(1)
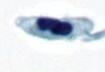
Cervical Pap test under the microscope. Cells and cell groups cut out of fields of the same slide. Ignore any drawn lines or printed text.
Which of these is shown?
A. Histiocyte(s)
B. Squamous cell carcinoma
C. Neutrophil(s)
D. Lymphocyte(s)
C. Neutrophil(s)
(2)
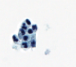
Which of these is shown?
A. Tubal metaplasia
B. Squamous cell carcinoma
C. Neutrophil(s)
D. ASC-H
C. Neutrophil(s)
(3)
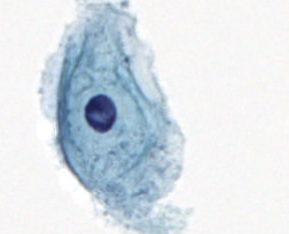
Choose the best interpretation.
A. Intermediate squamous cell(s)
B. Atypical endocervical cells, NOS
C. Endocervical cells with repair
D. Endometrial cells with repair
A. Intermediate squamous cell(s)